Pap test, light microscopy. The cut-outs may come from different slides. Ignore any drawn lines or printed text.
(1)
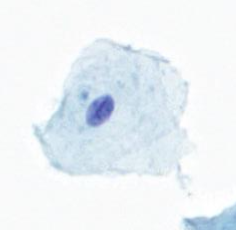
{"finding": "intermediate squamous cell(s)", "category": "normal cellular component"}
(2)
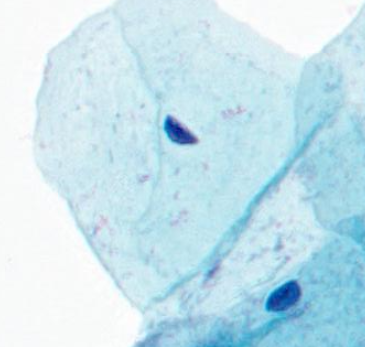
{"finding": "superficial squamous cell(s)", "category": "normal cellular component"}
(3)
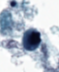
{"finding": "parabasal cell(s)", "category": "normal cellular component"}
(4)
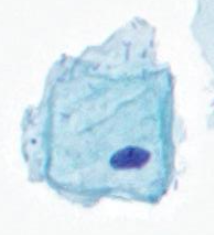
{"finding": "intermediate squamous cell(s)", "category": "normal cellular component"}
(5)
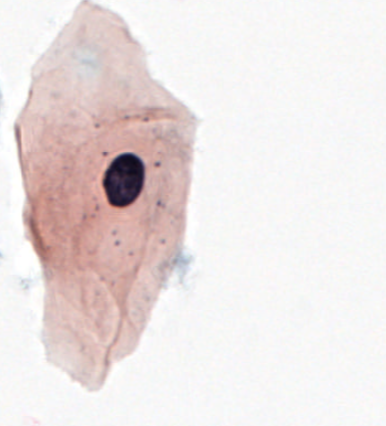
{"finding": "intermediate squamous cell(s)", "category": "normal cellular component"}